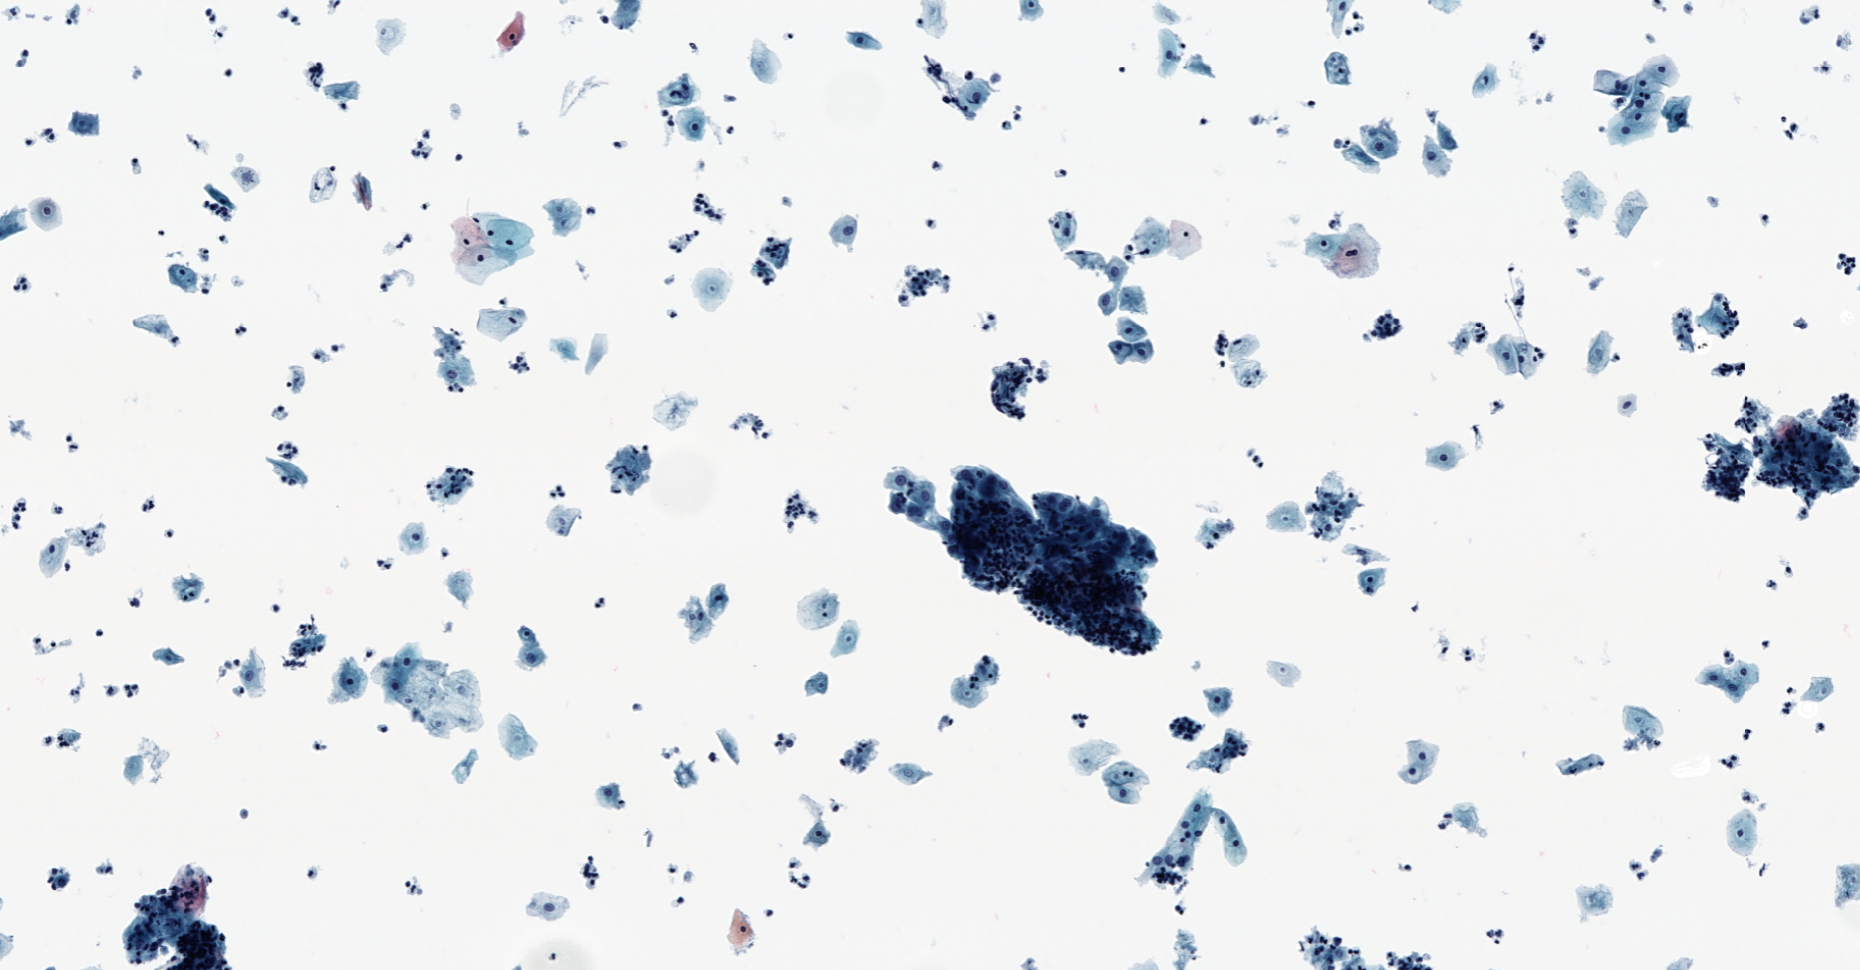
Gynecologic cytology (Pap test).
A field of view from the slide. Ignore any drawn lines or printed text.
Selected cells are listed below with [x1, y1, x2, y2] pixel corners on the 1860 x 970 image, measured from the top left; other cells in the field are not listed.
Endocervical cells with repair at [826, 423, 1237, 687]
Endocervical glandular cell(s) at [866, 457, 945, 512]
Squamous metaplasia at [1081, 256, 1133, 316]
Squamous metaplasia at [1101, 335, 1177, 379]